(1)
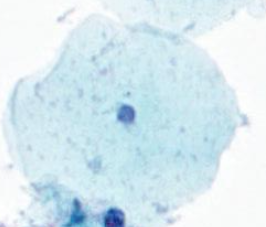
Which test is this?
Gynecologic cytology (Pap test).
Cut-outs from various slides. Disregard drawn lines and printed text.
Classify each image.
Interpretation: superficial squamous cell(s).
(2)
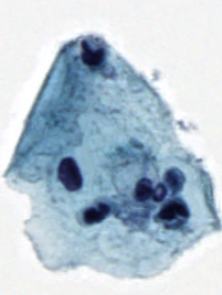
Intermediate squamous cell(s). Category: normal cellular component.
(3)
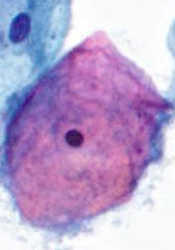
Read as shift in flora suggestive of bacterial vaginosis.